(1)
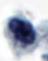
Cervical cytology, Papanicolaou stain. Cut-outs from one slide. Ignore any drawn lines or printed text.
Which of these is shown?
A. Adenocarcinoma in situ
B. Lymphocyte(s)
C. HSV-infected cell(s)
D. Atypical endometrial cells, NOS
B. Lymphocyte(s)
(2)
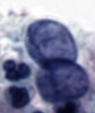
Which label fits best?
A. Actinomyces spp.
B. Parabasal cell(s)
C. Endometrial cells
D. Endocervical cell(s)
C. Endometrial cells